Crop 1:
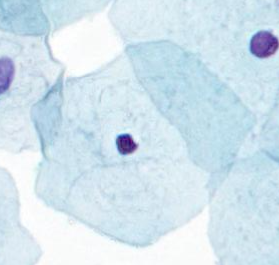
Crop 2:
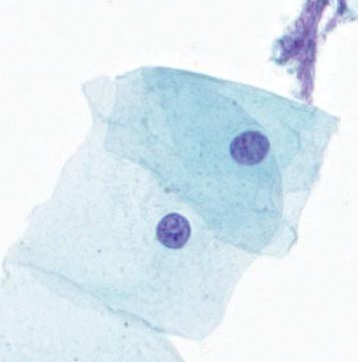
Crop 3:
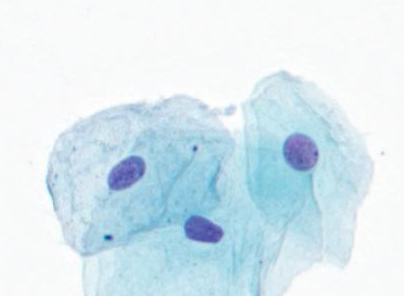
Papanicolaou-stained cervical cytology.
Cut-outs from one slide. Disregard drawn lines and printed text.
Crop 1: superficial squamous cell(s)
Crop 2: intermediate squamous cell(s)
Crop 3: intermediate squamous cell(s)